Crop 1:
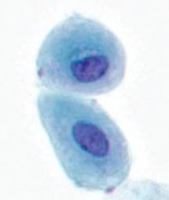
Gynecologic cytology (Pap test).
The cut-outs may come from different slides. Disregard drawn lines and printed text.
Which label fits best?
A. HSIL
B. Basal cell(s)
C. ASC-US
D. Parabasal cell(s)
D. Parabasal cell(s)
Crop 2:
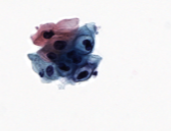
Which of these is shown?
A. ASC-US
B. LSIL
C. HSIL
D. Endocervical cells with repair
B. LSIL